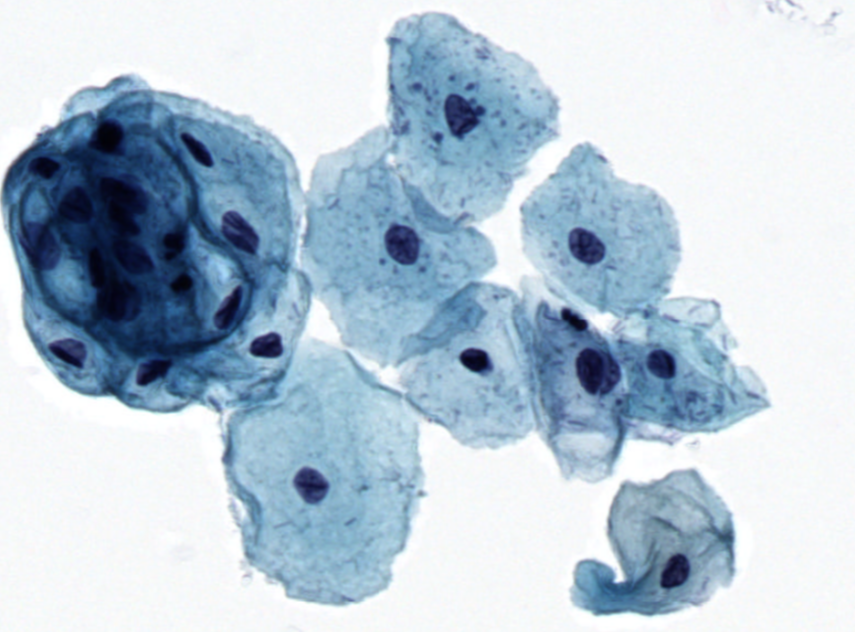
Papanicolaou-stained cervical cytology.
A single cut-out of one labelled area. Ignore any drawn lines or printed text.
Intermediate squamous cell(s).